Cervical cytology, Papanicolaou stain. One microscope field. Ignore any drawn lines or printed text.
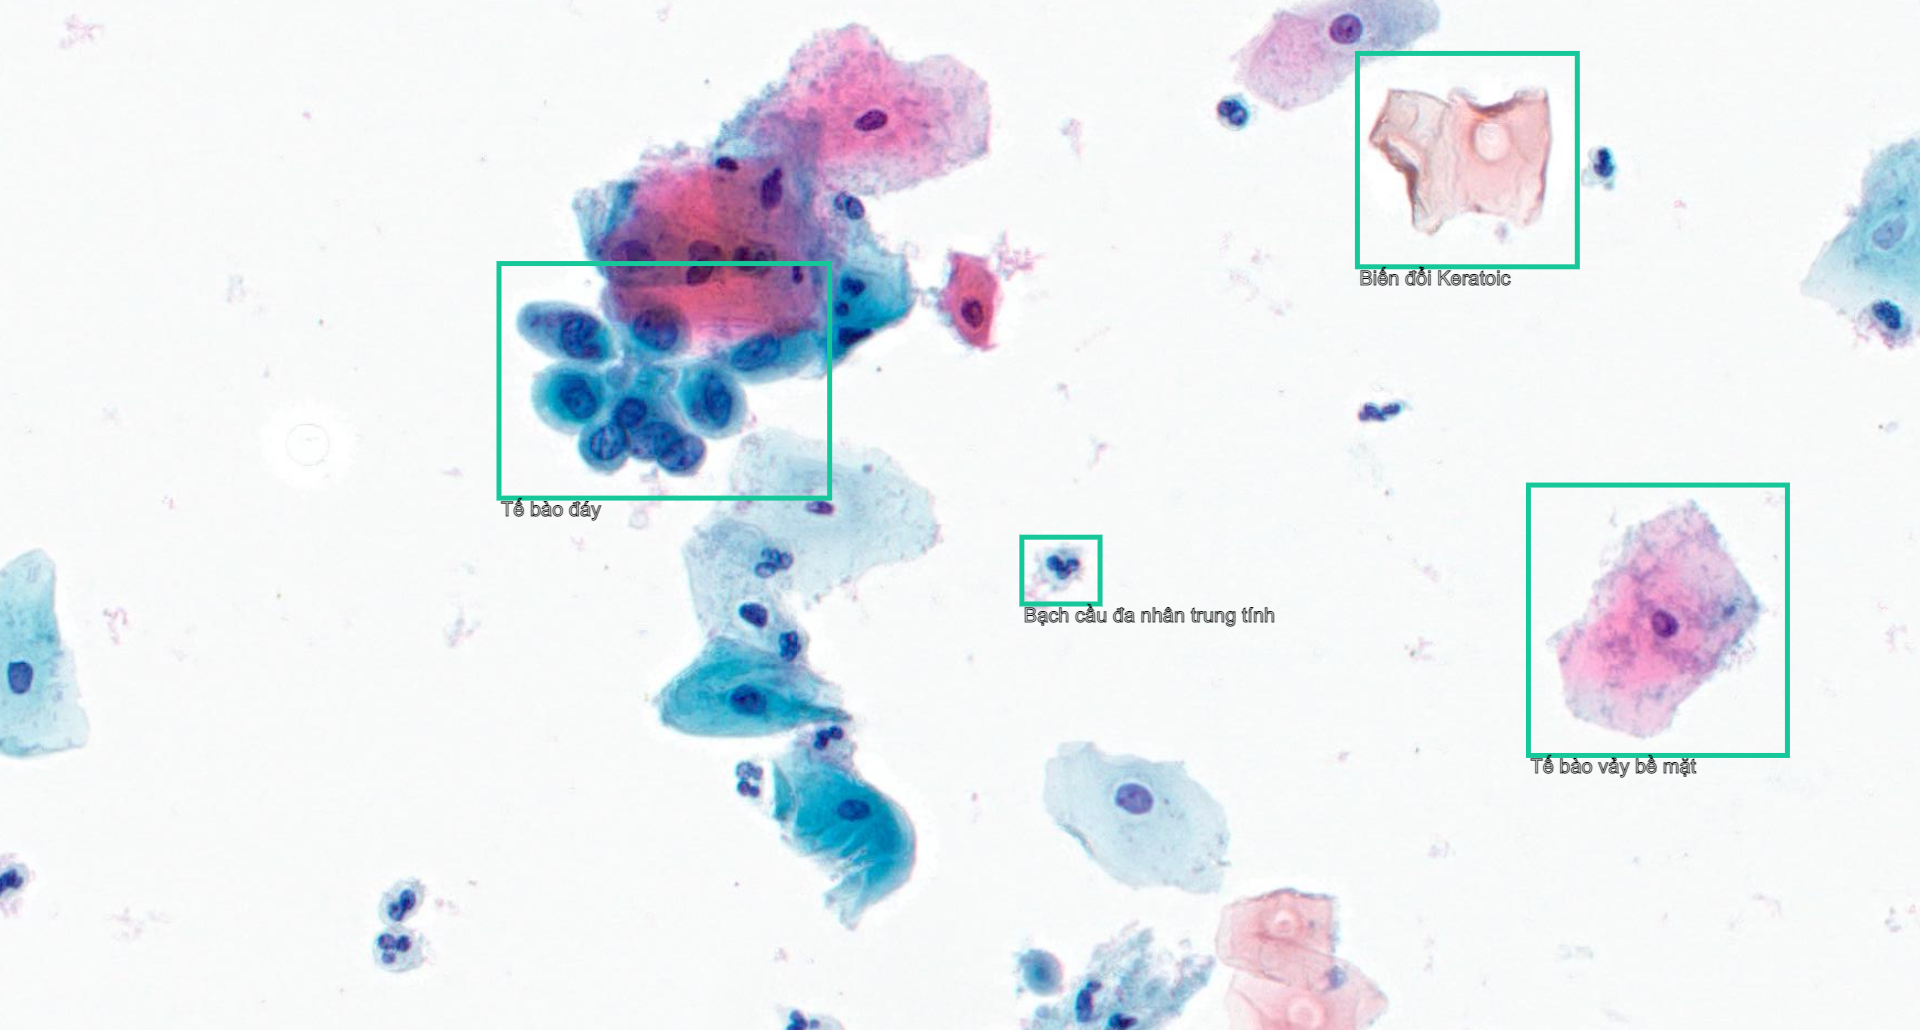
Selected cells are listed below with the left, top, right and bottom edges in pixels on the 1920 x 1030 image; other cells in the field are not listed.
- left=499, top=264, right=830, bottom=498: squamous metaplasia
- left=1027, top=721, right=1247, bottom=912: intermediate squamous cell(s)
- left=1357, top=53, right=1577, bottom=267: superficial squamous cell(s)
- left=1528, top=485, right=1787, bottom=755: superficial squamous cell(s)